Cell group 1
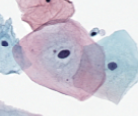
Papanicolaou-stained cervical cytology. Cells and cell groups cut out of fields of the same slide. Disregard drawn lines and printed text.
Superficial squamous cell(s). Category: normal cellular component.
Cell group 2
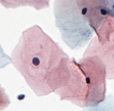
Read as superficial squamous cell(s).
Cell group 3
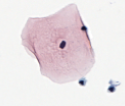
The finding here is superficial squamous cell(s).